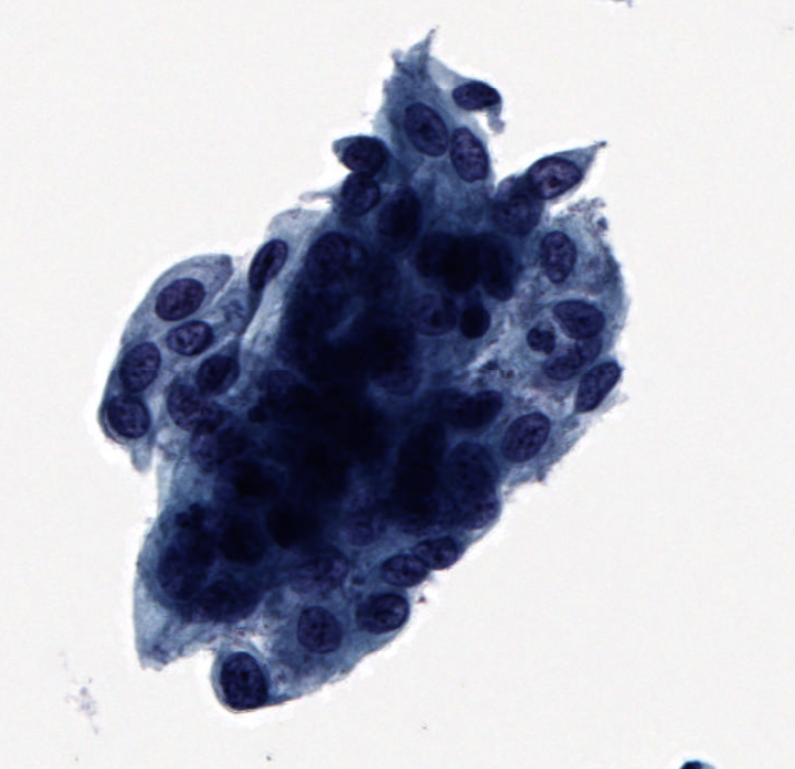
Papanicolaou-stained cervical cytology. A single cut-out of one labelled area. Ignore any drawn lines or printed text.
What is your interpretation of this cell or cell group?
Interpretation: ASC-H.